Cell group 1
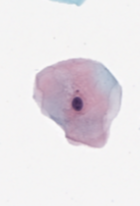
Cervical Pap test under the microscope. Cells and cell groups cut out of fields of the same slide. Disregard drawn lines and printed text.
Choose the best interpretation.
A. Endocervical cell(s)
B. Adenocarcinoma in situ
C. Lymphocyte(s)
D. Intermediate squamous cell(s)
D. Intermediate squamous cell(s)
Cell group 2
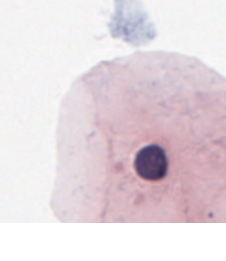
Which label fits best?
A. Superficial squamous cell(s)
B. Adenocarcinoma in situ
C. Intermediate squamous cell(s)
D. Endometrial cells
A. Superficial squamous cell(s)
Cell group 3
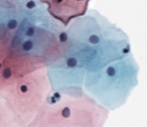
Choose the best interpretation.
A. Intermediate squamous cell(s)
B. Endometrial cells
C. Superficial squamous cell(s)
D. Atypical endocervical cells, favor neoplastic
A. Intermediate squamous cell(s)